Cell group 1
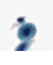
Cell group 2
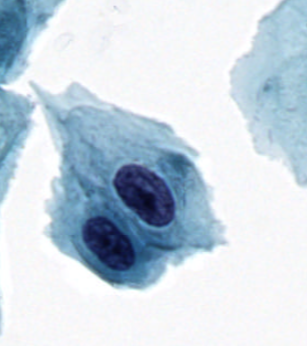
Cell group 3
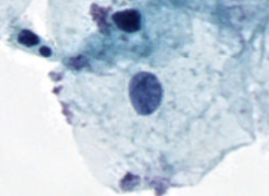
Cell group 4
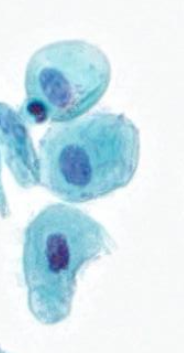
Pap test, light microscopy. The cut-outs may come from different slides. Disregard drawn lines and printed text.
Cell group 1: basal cell(s)
Cell group 2: low-grade squamous intraepithelial lesion (LSIL)
Cell group 3: intermediate squamous cell(s)
Cell group 4: squamous metaplasia